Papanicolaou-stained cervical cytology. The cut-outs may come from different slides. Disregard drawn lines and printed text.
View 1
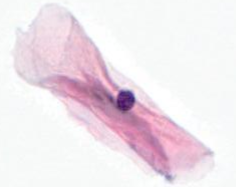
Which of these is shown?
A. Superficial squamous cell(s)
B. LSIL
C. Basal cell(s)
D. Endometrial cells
A. Superficial squamous cell(s)
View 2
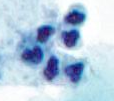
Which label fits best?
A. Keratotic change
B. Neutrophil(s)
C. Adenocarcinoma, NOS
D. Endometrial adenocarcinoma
B. Neutrophil(s)
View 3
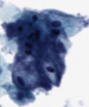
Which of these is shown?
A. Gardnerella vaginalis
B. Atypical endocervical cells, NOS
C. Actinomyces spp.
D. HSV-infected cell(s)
A. Gardnerella vaginalis